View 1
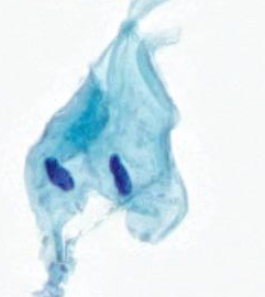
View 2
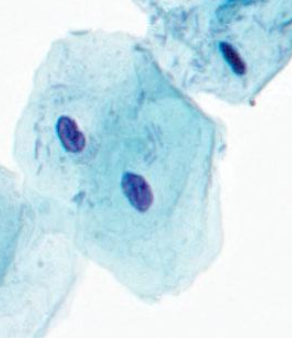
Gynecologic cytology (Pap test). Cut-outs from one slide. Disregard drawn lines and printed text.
View 1: superficial squamous cell(s)
View 2: superficial squamous cell(s)